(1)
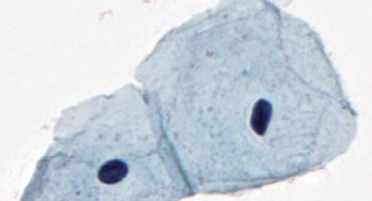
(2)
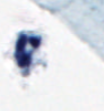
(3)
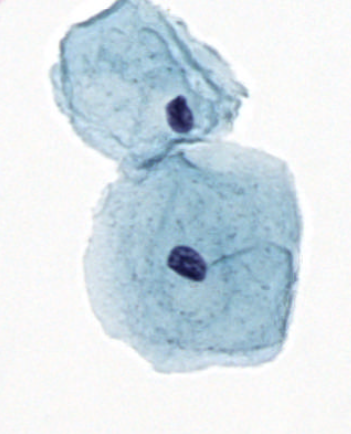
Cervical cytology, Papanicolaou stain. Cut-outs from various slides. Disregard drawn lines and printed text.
Image 1: intermediate squamous cell(s)
Image 2: polymorphonuclear neutrophil(s)
Image 3: intermediate squamous cell(s)